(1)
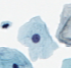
Pap test, light microscopy.
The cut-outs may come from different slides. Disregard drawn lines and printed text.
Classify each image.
Intermediate squamous cell(s). Category: normal cellular component.
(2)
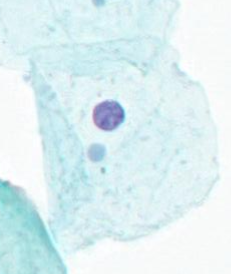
Intermediate squamous cell(s). Category: normal cellular component.
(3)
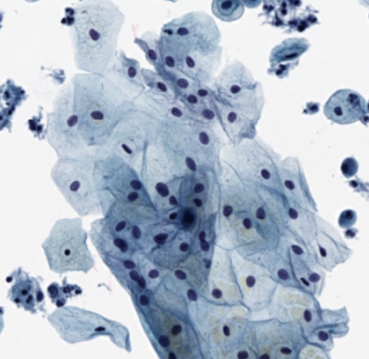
This shows intermediate squamous cell(s).
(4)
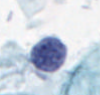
Read as lymphocyte(s).
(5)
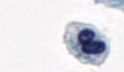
Read as polymorphonuclear neutrophil(s).
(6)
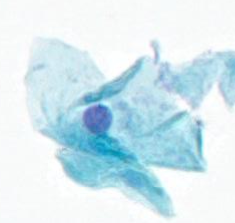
Intermediate squamous cell(s).